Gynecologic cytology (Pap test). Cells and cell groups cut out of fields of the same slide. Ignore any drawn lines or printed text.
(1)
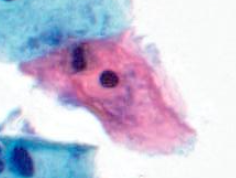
Superficial squamous cell(s). Category: normal cellular component.
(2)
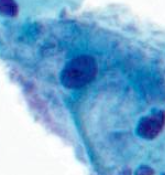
Read as Gardnerella vaginalis (shift in flora suggestive of bacterial vaginosis).
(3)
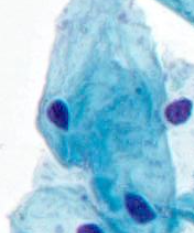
This shows superficial squamous cell(s).
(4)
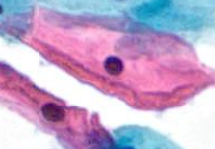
Seen here: superficial squamous cell(s) (category: normal cellular component).
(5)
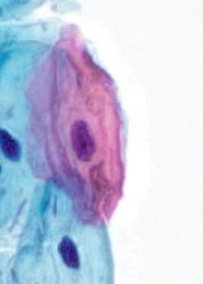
Seen here: superficial squamous cell(s) (category: normal cellular component).
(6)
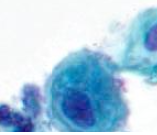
Squamous metaplasia.
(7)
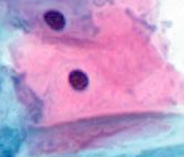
This shows superficial squamous cell(s).
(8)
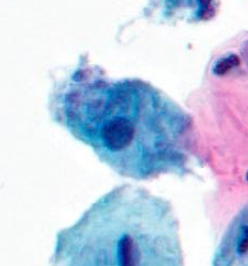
Seen here: Gardnerella vaginalis (shift in flora suggestive of bacterial vaginosis) (category: organism).